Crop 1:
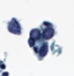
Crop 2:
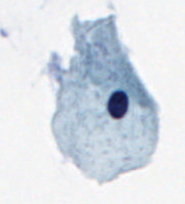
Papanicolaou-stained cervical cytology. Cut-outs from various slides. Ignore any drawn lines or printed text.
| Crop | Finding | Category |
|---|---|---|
| 1 | atypical squamous cells, cannot exclude HSIL (ASC-H) | epithelial cell abnormality, squamous |
| 2 | intermediate squamous cell(s) | normal cellular component |